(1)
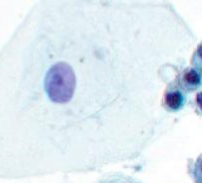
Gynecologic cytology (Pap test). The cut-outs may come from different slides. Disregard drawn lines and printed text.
Finding: intermediate squamous cell(s)
Category: normal cellular component
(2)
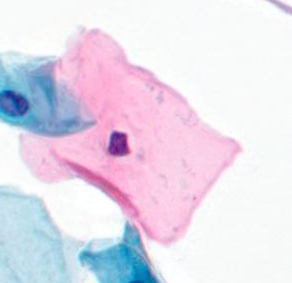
Finding: superficial squamous cell(s)
Category: normal cellular component
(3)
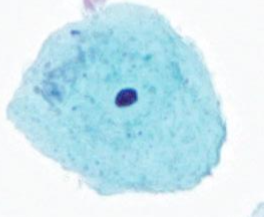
Finding: superficial squamous cell(s)
Category: normal cellular component
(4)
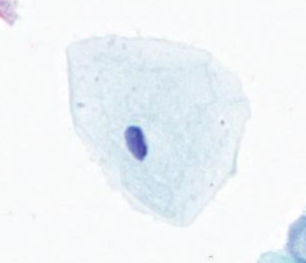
Finding: intermediate squamous cell(s)
Category: normal cellular component
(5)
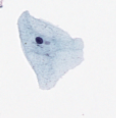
Finding: intermediate squamous cell(s)
Category: normal cellular component
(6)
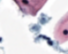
Finding: Trichomonas vaginalis
Category: organism